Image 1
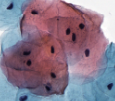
Pap test, light microscopy.
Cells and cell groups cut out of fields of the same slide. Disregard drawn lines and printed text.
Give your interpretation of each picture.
The finding here is superficial squamous cell(s).
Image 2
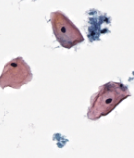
Superficial squamous cell(s).
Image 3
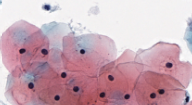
This shows superficial squamous cell(s).
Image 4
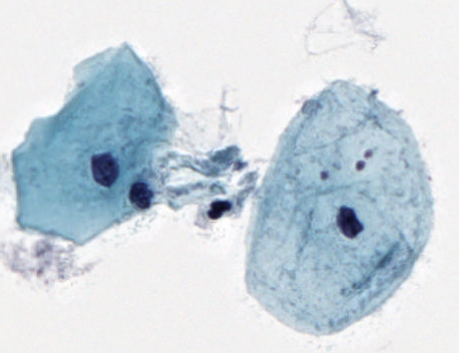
The finding here is superficial squamous cell(s).
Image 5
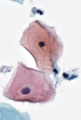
The finding here is superficial squamous cell(s).
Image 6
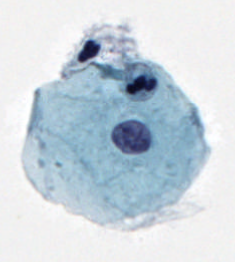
This shows intermediate squamous cell(s).
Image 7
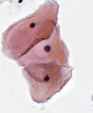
The finding here is superficial squamous cell(s).
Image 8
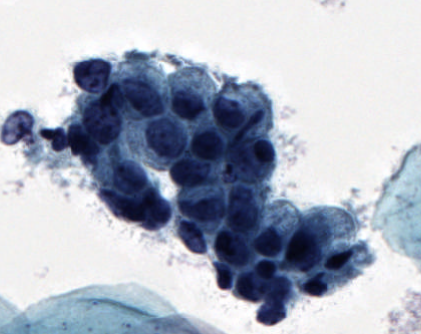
This shows endocervical cell(s).